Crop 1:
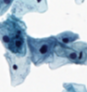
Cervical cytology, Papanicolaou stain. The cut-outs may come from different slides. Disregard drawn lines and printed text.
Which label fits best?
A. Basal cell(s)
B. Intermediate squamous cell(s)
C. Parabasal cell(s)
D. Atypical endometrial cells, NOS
B. Intermediate squamous cell(s)
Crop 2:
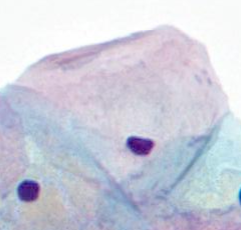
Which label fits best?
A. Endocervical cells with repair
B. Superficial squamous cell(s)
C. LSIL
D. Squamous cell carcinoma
B. Superficial squamous cell(s)
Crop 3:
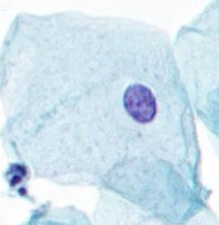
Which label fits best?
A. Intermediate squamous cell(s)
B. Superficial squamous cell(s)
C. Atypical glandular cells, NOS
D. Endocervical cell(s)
A. Intermediate squamous cell(s)